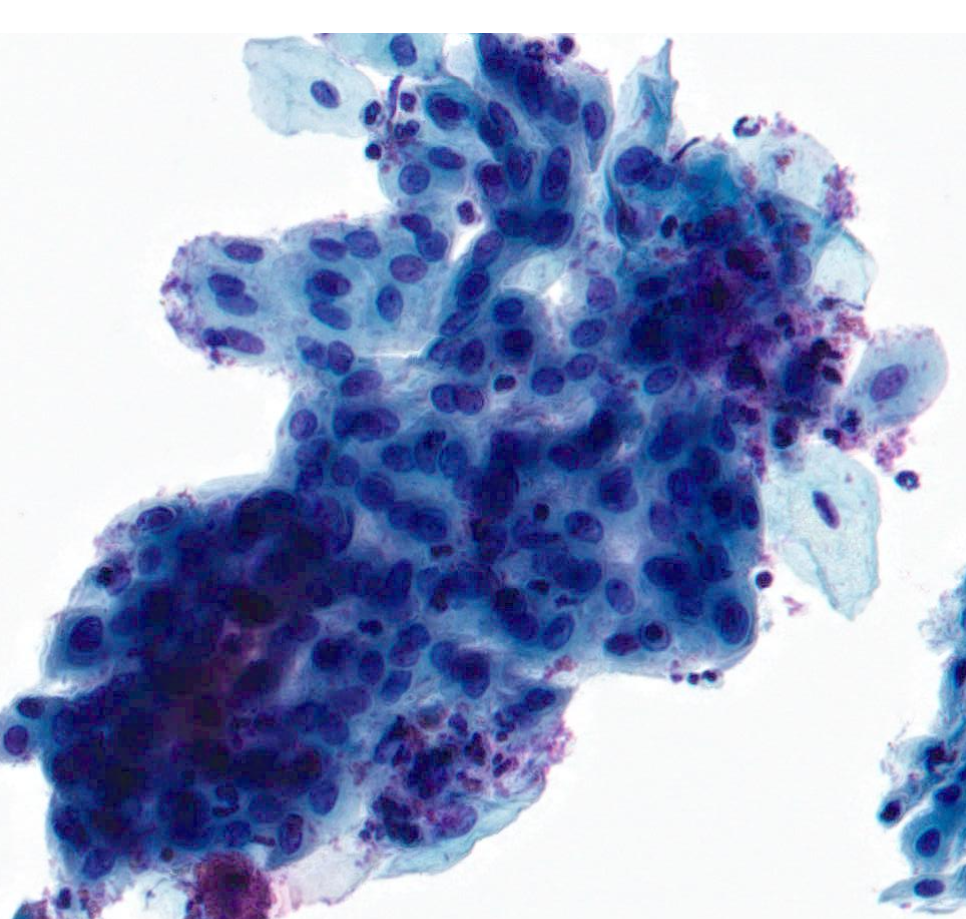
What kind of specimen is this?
Cervical cytology, Papanicolaou stain.
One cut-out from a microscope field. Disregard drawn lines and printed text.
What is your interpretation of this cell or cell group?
Interpretation: parabasal cell(s).